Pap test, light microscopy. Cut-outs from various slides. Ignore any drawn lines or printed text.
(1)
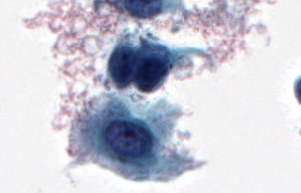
Finding: squamous cell carcinoma
Category: epithelial cell abnormality, squamous
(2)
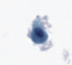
Finding: parabasal cell(s)
Category: normal cellular component
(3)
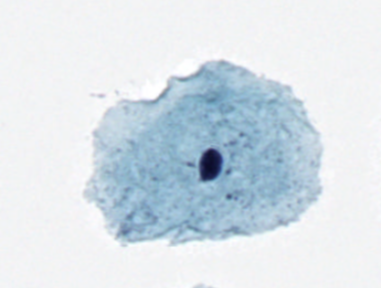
Finding: superficial squamous cell(s)
Category: normal cellular component